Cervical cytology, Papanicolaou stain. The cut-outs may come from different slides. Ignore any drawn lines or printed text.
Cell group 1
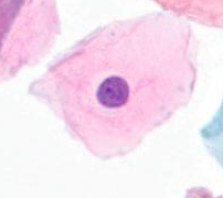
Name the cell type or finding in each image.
Read as intermediate squamous cell(s).
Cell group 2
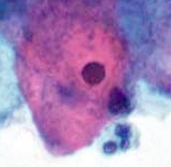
This shows superficial squamous cell(s).
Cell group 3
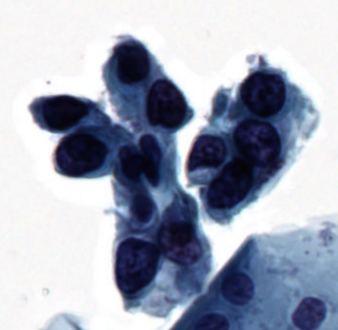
High-grade squamous intraepithelial lesion (HSIL). Category: epithelial cell abnormality, squamous.
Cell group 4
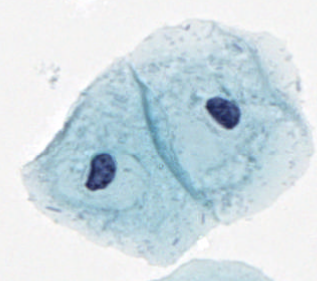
This shows intermediate squamous cell(s).